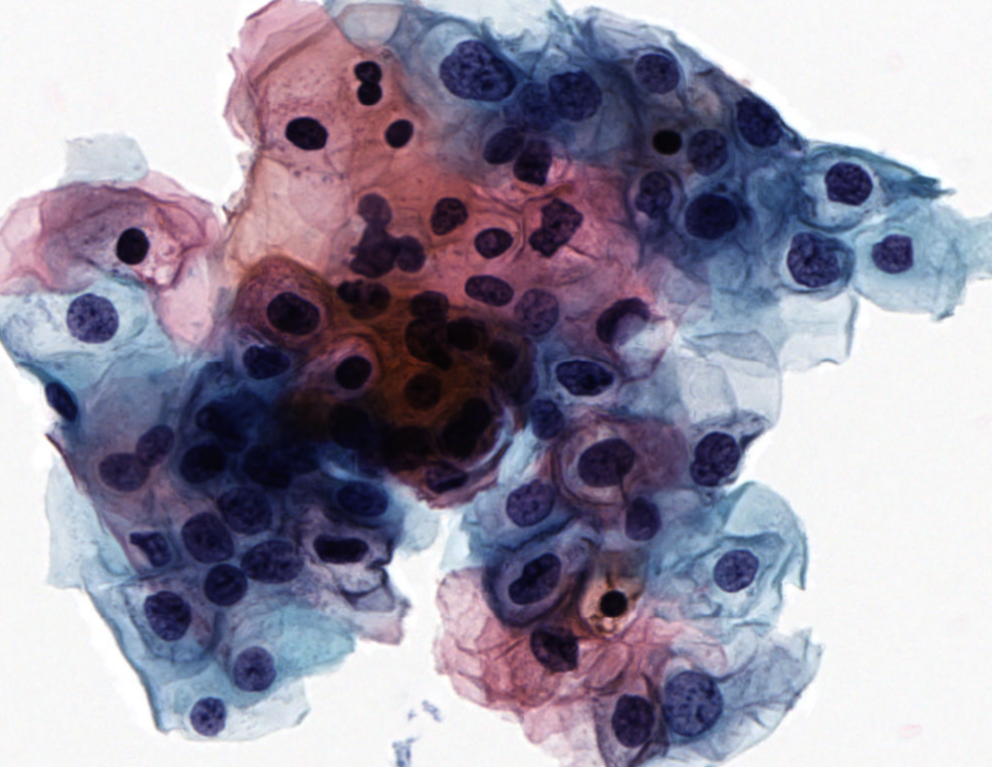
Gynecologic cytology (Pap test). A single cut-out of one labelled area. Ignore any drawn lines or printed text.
Finding: LSIL
Category: epithelial cell abnormality, squamous